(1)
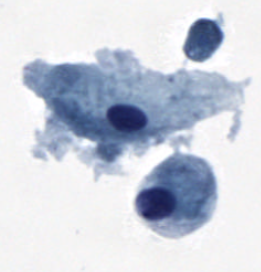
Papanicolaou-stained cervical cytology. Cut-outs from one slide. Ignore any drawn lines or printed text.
This shows parabasal cell(s).
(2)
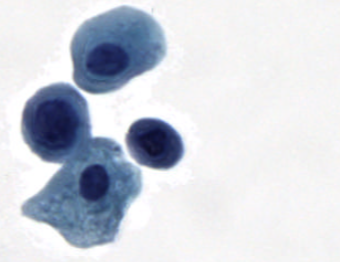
ASC-H.
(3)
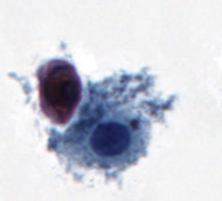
Interpretation: parabasal cell(s).
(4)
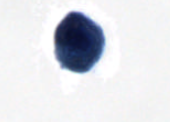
Seen here: basal cell(s) (category: normal cellular component).
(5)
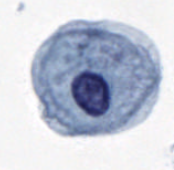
Read as parabasal cell(s).
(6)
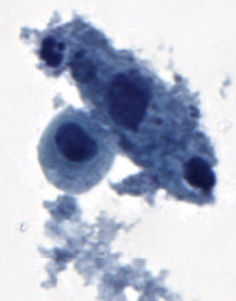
Seen here: parabasal cell(s) (category: normal cellular component).
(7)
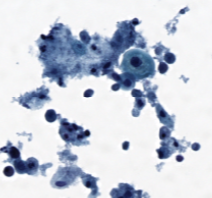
The finding here is parabasal cell(s).
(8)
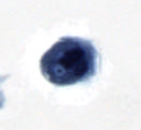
Basal cell(s). Category: normal cellular component.